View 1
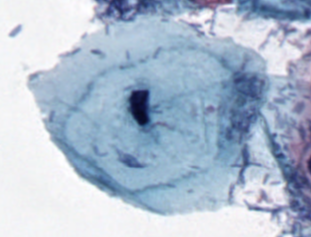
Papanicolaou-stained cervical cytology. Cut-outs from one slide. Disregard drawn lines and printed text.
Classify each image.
Intermediate squamous cell(s).
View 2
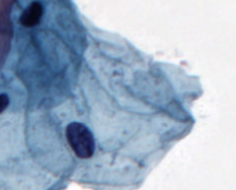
Intermediate squamous cell(s). Category: normal cellular component.